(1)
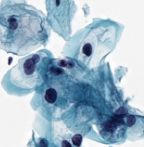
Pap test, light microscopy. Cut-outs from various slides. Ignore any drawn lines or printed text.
{"finding": "LSIL", "category": "epithelial cell abnormality, squamous"}
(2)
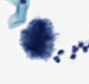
{"finding": "Actinomyces spp.", "category": "organism"}
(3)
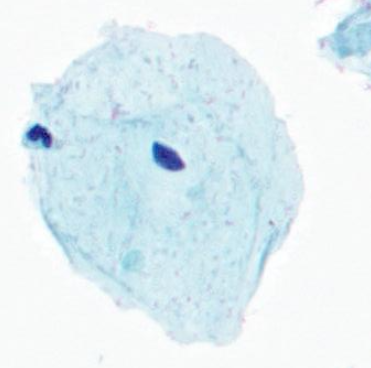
{"finding": "superficial squamous cell(s)", "category": "normal cellular component"}
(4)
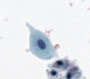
{"finding": "squamous metaplasia", "category": "non-neoplastic finding"}
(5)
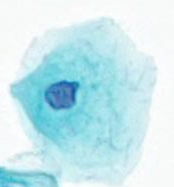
{"finding": "intermediate squamous cell(s)", "category": "normal cellular component"}
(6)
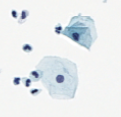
{"finding": "intermediate squamous cell(s)", "category": "normal cellular component"}